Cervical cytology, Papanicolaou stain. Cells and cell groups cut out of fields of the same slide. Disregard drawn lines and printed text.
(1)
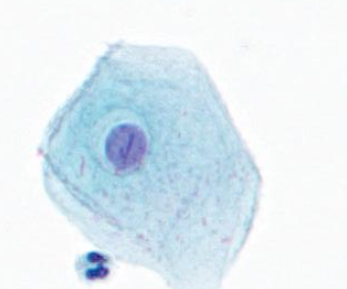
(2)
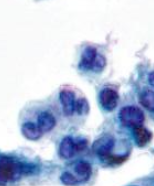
Image 1: intermediate squamous cell(s)
Image 2: neutrophil(s)